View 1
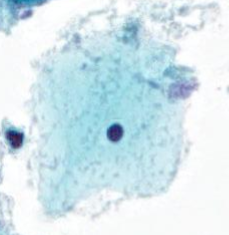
Gynecologic cytology (Pap test).
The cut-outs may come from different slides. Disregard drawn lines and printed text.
Finding: Gardnerella vaginalis
Category: organism
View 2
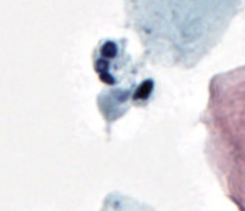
Finding: Trichomonas vaginalis
Category: organism
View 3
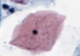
Finding: superficial squamous cell(s)
Category: normal cellular component